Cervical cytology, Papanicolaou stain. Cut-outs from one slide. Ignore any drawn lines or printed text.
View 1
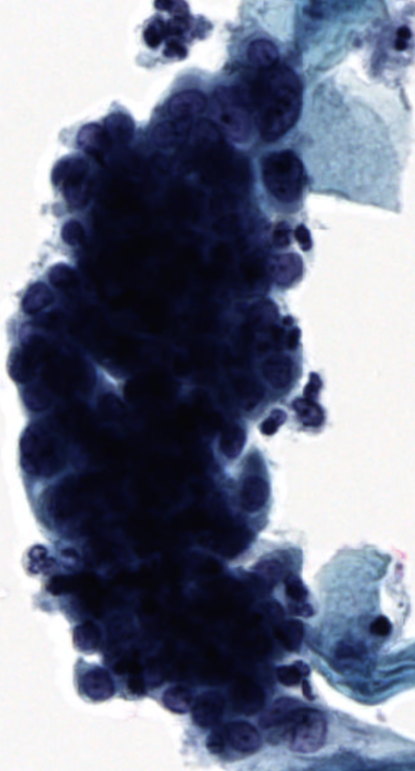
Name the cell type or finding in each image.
Read as endometrial cells.
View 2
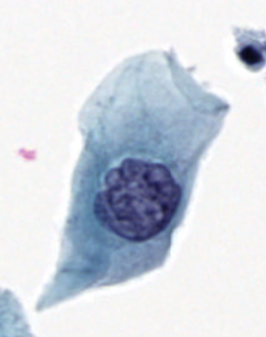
Interpretation: LSIL.
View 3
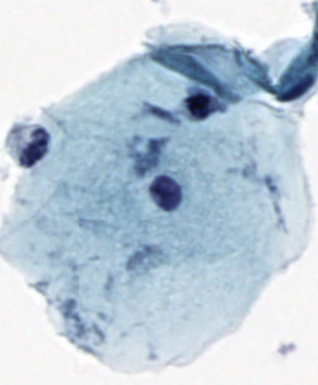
Superficial squamous cell(s). Category: normal cellular component.
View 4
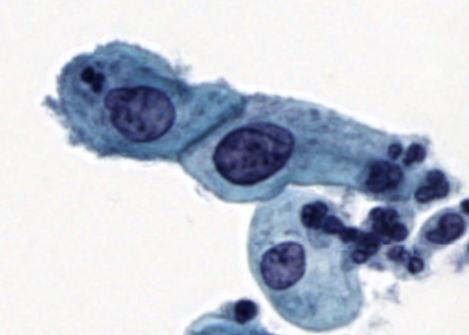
This shows LSIL.
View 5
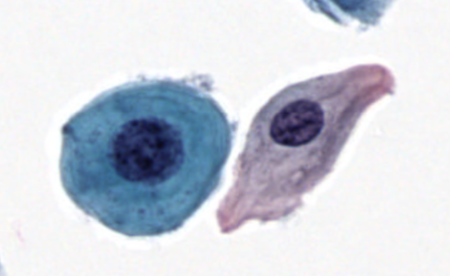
Squamous metaplasia.